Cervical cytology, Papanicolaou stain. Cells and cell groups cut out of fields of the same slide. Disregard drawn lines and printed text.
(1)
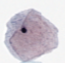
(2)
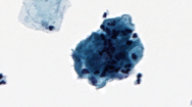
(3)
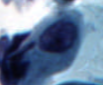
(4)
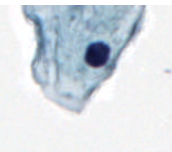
Image 1: superficial squamous cell(s)
Image 2: squamous cell(s) with repair
Image 3: squamous cell(s) with repair
Image 4: superficial squamous cell(s)